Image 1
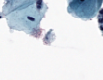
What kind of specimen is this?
Gynecologic cytology (Pap test).
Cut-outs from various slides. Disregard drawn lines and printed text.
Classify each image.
Seen here: Trichomonas vaginalis (category: organism).
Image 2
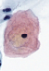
The finding here is superficial squamous cell(s).